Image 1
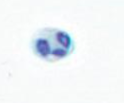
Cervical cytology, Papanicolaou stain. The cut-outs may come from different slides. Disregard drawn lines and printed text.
{"finding": "neutrophil(s)"}
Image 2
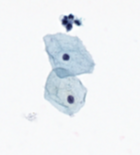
{"finding": "intermediate squamous cell(s)", "category": "normal cellular component"}
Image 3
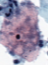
{"finding": "Gardnerella vaginalis", "category": "organism"}
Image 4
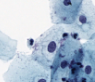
{"finding": "intermediate squamous cell(s)", "category": "normal cellular component"}